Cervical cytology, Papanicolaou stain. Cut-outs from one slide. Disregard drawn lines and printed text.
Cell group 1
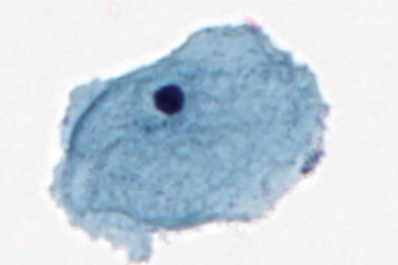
Seen here: superficial squamous cell(s) (category: normal cellular component).
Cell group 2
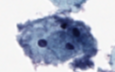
Gardnerella vaginalis (shift in flora suggestive of bacterial vaginosis). Category: organism.
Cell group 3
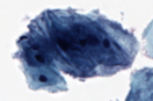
Interpretation: Gardnerella vaginalis (shift in flora suggestive of bacterial vaginosis).
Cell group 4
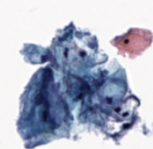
Gardnerella vaginalis (shift in flora suggestive of bacterial vaginosis). Category: organism.